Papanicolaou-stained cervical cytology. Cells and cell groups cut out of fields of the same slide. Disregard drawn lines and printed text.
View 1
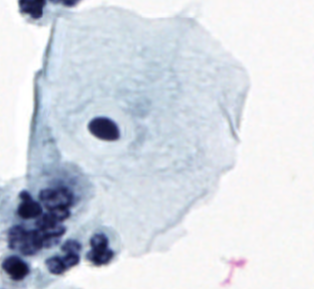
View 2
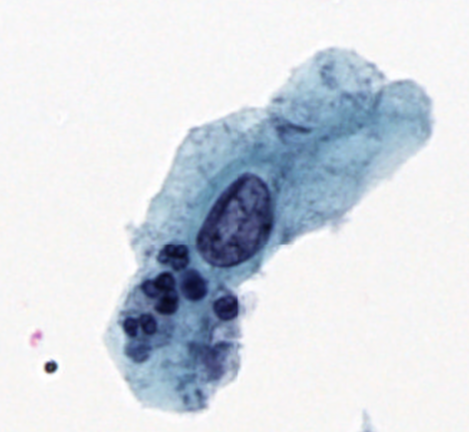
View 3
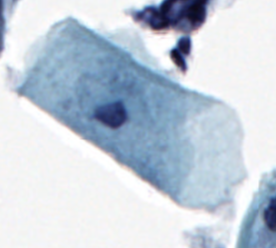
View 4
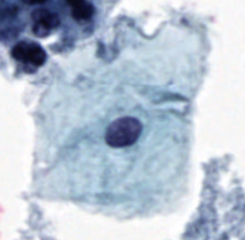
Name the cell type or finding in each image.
View 1: superficial squamous cell(s)
View 2: ASC-US
View 3: intermediate squamous cell(s)
View 4: superficial squamous cell(s)